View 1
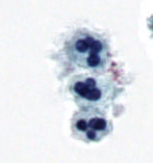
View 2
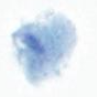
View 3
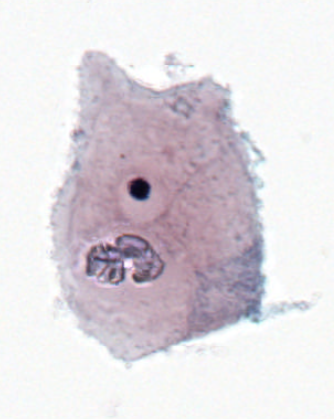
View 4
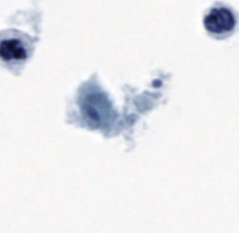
Gynecologic cytology (Pap test).
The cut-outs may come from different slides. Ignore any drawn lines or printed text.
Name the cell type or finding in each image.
View 1: neutrophil(s)
View 2: Trichomonas vaginalis
View 3: superficial squamous cell(s)
View 4: Trichomonas vaginalis